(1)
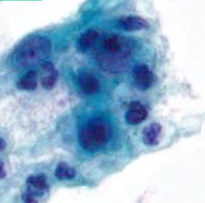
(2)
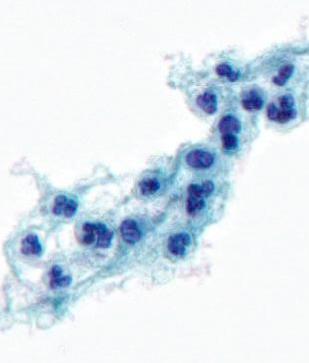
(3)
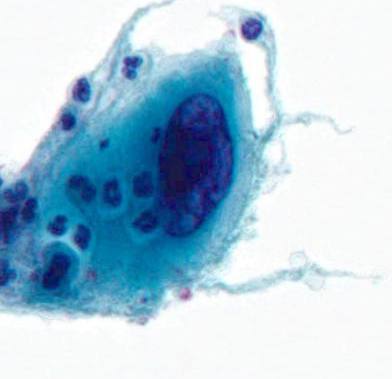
Cervical Pap test under the microscope.
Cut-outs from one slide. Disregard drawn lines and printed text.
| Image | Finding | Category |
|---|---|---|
| 1 | high-grade squamous intraepithelial lesion (HSIL) | epithelial cell abnormality, squamous |
| 2 | polymorphonuclear neutrophil(s) | - |
| 3 | squamous cell carcinoma | epithelial cell abnormality, squamous |